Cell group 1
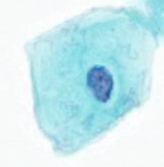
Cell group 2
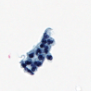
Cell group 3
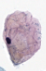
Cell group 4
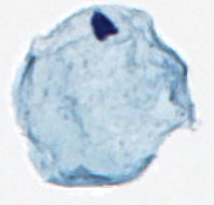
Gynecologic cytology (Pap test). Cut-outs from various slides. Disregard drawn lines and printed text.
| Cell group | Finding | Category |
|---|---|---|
| 1 | intermediate squamous cell(s) | normal cellular component |
| 2 | polymorphonuclear neutrophil(s) | - |
| 3 | superficial squamous cell(s) | normal cellular component |
| 4 | superficial squamous cell(s) | normal cellular component |